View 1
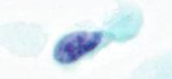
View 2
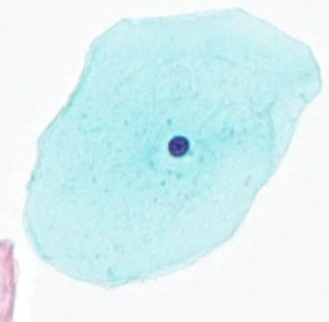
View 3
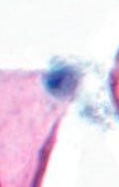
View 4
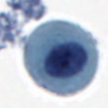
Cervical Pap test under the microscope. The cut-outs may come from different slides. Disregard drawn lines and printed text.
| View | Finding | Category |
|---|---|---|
| 1 | ASC-H | epithelial cell abnormality, squamous |
| 2 | superficial squamous cell(s) | normal cellular component |
| 3 | Trichomonas vaginalis | organism |
| 4 | parabasal cell(s) | normal cellular component |